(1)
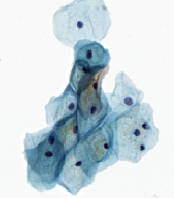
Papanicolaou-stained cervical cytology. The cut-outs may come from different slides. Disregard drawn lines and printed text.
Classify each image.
This shows intermediate squamous cell(s).
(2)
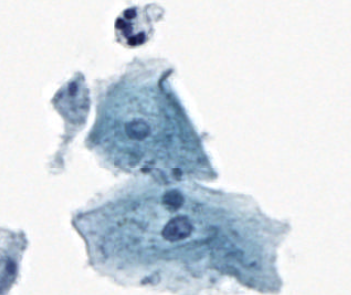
Seen here: Gardnerella vaginalis (category: organism).
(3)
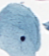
Superficial squamous cell(s).
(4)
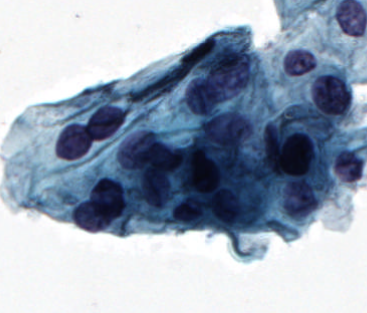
Read as LSIL.